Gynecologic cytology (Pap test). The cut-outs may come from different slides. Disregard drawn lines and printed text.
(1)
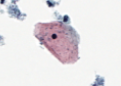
Finding: superficial squamous cell(s)
Category: normal cellular component
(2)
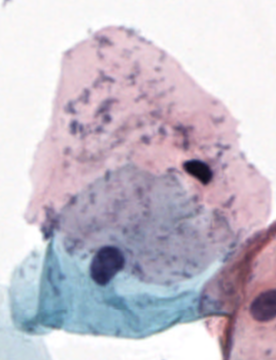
Finding: superficial squamous cell(s)
Category: normal cellular component
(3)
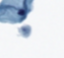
Finding: Trichomonas vaginalis
Category: organism
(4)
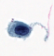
Finding: squamous metaplasia
Category: non-neoplastic finding
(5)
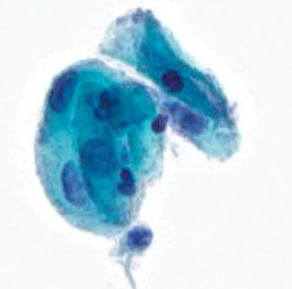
Finding: ASC-US
Category: epithelial cell abnormality, squamous